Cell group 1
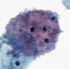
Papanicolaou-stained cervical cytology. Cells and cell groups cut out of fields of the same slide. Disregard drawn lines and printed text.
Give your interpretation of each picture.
Interpretation: shift in flora suggestive of bacterial vaginosis.
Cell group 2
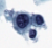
Read as high-grade squamous intraepithelial lesion (HSIL).
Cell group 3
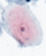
Seen here: superficial squamous cell(s) (category: normal cellular component).
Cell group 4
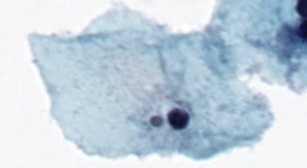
Seen here: intermediate squamous cell(s) (category: normal cellular component).
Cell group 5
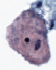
This shows shift in flora suggestive of bacterial vaginosis.
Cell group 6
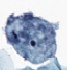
Shift in flora suggestive of bacterial vaginosis.